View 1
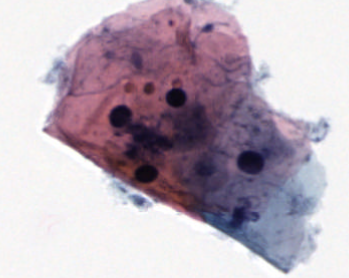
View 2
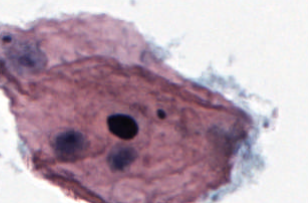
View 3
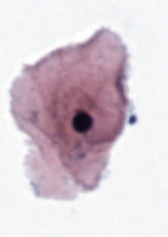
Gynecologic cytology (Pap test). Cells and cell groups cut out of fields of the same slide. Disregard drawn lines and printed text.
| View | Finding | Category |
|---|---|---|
| 1 | superficial squamous cell(s) | normal cellular component |
| 2 | superficial squamous cell(s) | normal cellular component |
| 3 | superficial squamous cell(s) | normal cellular component |